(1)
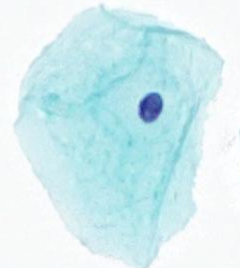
Cervical Pap test under the microscope.
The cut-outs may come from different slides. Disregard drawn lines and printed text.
The finding here is superficial squamous cell(s).
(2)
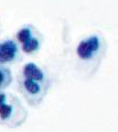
Interpretation: polymorphonuclear neutrophil(s).
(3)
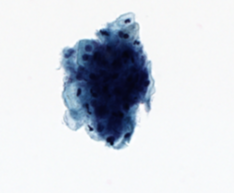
This shows atypical squamous cells of undetermined significance (ASC-US).
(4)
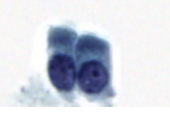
Interpretation: endocervical cell(s).
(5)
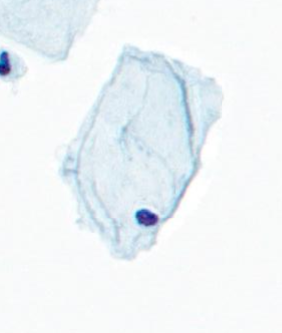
Superficial squamous cell(s).
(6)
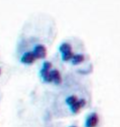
Polymorphonuclear neutrophil(s).
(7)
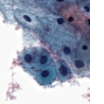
The finding here is squamous metaplasia.
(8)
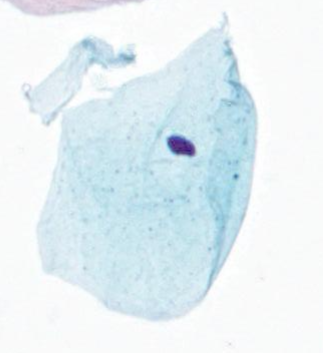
This shows superficial squamous cell(s).